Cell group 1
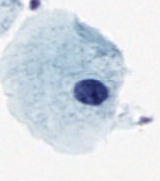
Gynecologic cytology (Pap test).
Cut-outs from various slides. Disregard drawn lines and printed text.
This shows intermediate squamous cell(s).
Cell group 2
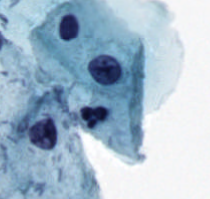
Read as intermediate squamous cell(s).
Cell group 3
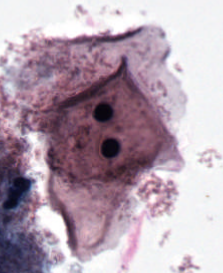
Superficial squamous cell(s). Category: normal cellular component.
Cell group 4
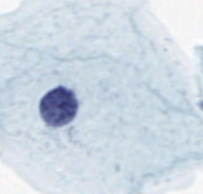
Interpretation: intermediate squamous cell(s).
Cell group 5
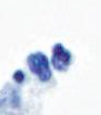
The finding here is neutrophil(s).
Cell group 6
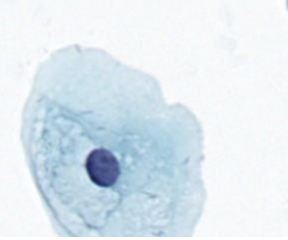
Intermediate squamous cell(s). Category: normal cellular component.
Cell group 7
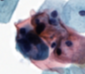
LSIL.
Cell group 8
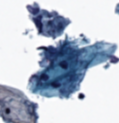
The finding here is Gardnerella vaginalis.